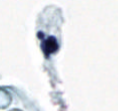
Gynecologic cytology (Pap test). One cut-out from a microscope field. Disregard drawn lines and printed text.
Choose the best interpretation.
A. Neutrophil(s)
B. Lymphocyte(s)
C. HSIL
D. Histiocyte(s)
A. Neutrophil(s)